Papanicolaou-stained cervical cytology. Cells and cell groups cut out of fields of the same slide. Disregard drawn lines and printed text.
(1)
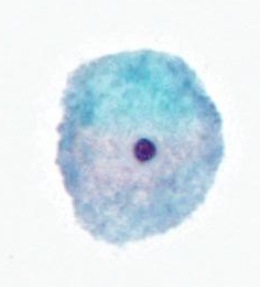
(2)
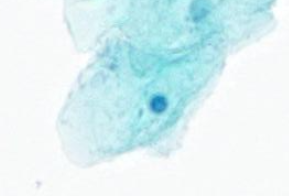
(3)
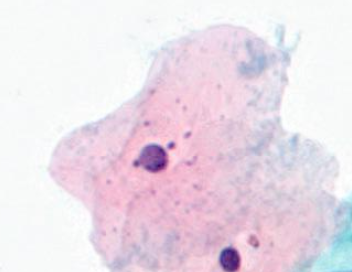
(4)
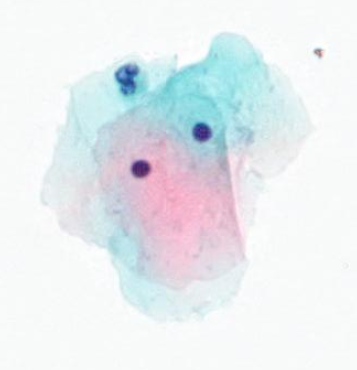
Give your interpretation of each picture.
Image 1: Gardnerella vaginalis
Image 2: superficial squamous cell(s)
Image 3: superficial squamous cell(s)
Image 4: superficial squamous cell(s)